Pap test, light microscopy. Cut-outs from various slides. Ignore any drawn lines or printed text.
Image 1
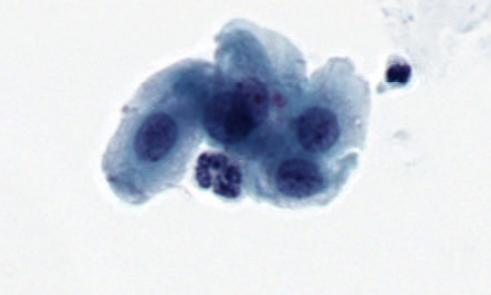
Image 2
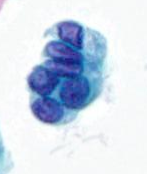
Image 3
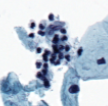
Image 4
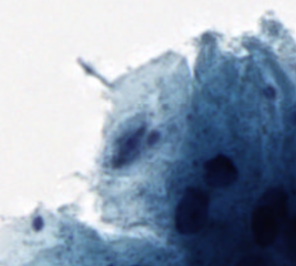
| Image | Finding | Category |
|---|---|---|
| 1 | parabasal cell(s) | normal cellular component |
| 2 | endocervical glandular cell(s) | normal cellular component |
| 3 | neutrophil(s) | - |
| 4 | Trichomonas vaginalis | organism |